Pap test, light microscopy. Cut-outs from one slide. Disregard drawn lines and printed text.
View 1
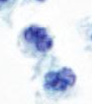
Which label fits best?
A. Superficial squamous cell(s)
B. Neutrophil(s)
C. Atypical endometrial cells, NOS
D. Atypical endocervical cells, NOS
B. Neutrophil(s)
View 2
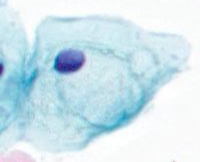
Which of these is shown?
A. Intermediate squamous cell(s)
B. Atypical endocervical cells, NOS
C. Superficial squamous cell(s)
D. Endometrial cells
A. Intermediate squamous cell(s)
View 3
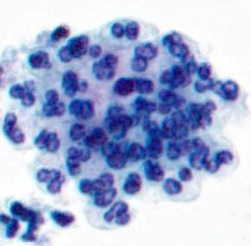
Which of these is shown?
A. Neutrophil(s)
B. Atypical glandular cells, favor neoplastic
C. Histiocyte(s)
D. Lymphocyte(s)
A. Neutrophil(s)